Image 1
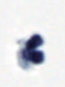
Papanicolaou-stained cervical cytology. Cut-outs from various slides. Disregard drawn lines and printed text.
{"finding": "neutrophil(s)"}
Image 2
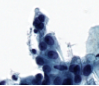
{"finding": "LSIL", "category": "epithelial cell abnormality, squamous"}
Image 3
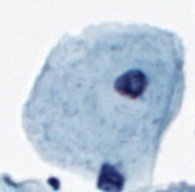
{"finding": "intermediate squamous cell(s)", "category": "normal cellular component"}
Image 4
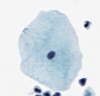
{"finding": "superficial squamous cell(s)", "category": "normal cellular component"}